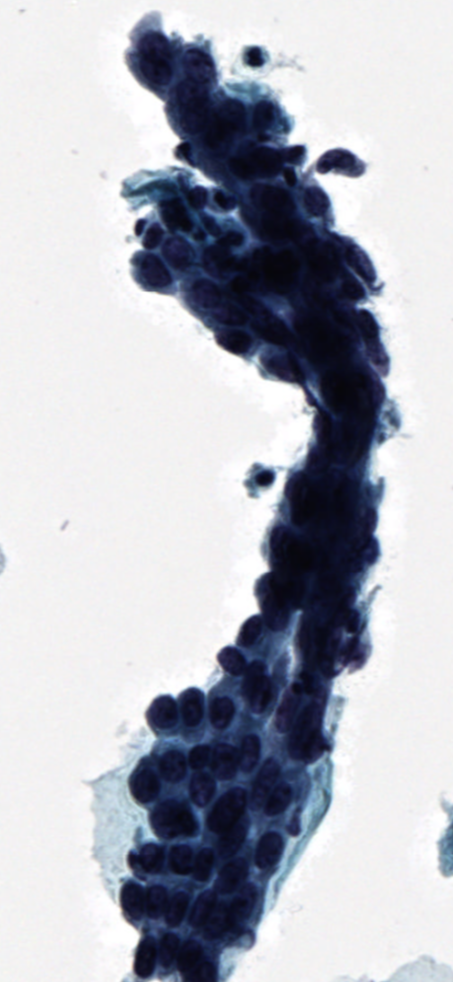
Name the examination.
Cervical cytology, Papanicolaou stain.
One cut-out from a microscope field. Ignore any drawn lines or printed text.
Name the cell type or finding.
Endometrial cells.